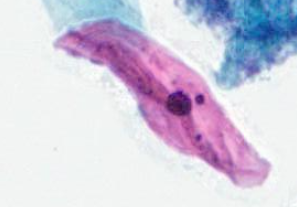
Pap test, light microscopy.
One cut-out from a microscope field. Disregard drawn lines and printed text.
Superficial squamous cell(s). Category: normal cellular component.